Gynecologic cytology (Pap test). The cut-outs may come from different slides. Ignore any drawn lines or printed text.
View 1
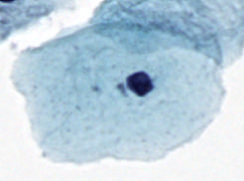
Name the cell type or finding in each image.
Intermediate squamous cell(s).
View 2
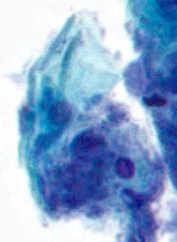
Gardnerella vaginalis.
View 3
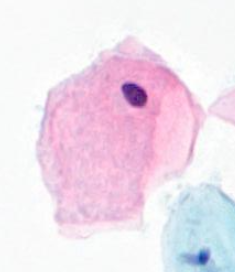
The finding here is superficial squamous cell(s).
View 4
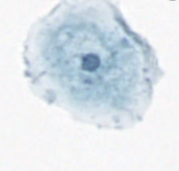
The finding here is squamous cell(s) with a perinuclear halo.
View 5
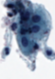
This shows parabasal cell(s).